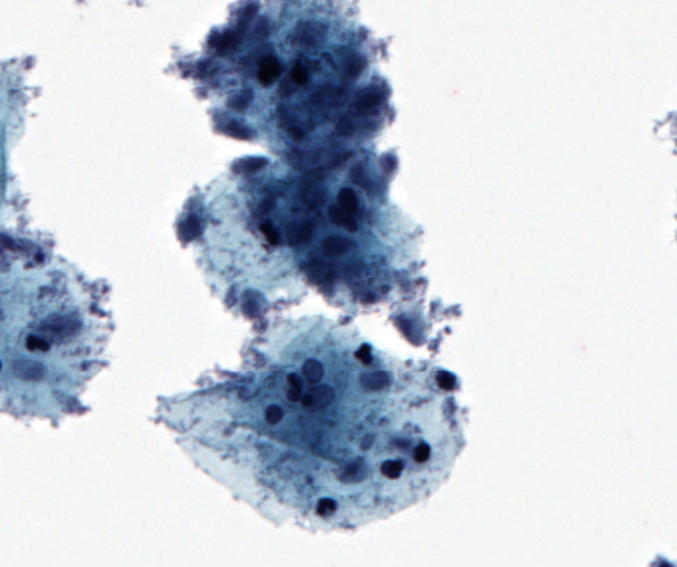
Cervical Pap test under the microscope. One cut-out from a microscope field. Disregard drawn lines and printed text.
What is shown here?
This shows Gardnerella vaginalis (shift in flora suggestive of bacterial vaginosis).